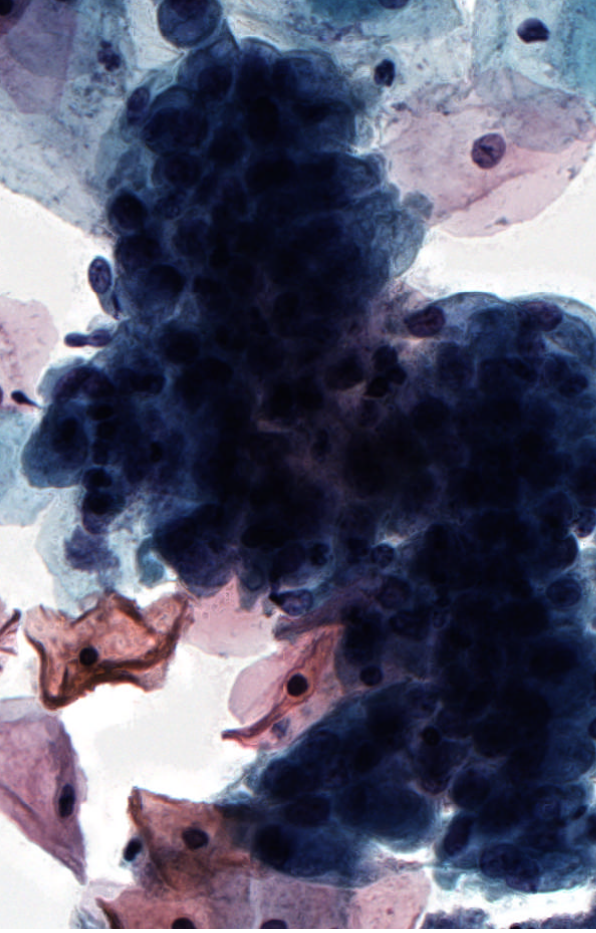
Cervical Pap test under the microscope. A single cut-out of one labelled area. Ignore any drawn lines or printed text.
Finding: endocervical cell(s)
Category: normal cellular component